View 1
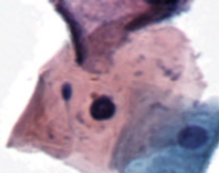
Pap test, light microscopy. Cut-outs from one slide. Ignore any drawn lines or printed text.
{"finding": "superficial squamous cell(s)", "category": "normal cellular component"}
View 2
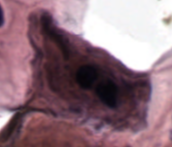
{"finding": "superficial squamous cell(s)", "category": "normal cellular component"}
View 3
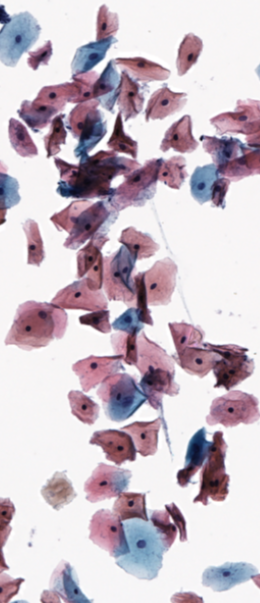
{"finding": "Candida spp.", "category": "organism"}
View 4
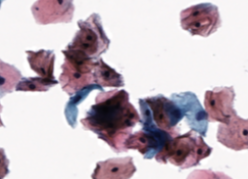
{"finding": "superficial squamous cell(s)", "category": "normal cellular component"}
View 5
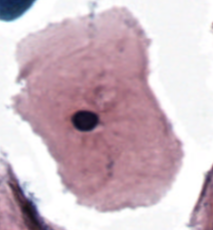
{"finding": "superficial squamous cell(s)", "category": "normal cellular component"}
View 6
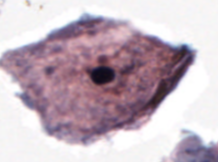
{"finding": "superficial squamous cell(s)", "category": "normal cellular component"}